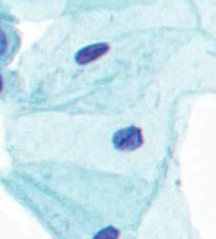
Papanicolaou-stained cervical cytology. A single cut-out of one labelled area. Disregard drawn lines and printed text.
Intermediate squamous cell(s).